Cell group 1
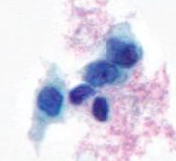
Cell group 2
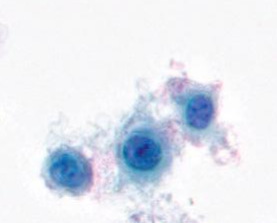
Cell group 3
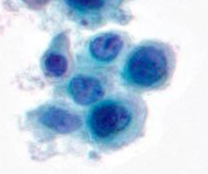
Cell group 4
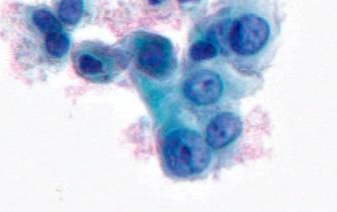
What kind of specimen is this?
Cervical cytology, Papanicolaou stain.
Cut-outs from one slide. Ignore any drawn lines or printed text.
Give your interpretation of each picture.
Cell group 1: HSIL
Cell group 2: HSIL
Cell group 3: HSIL
Cell group 4: HSIL